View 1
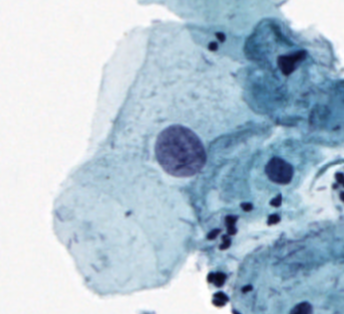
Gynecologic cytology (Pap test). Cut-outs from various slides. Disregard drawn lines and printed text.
Seen here: intermediate squamous cell(s) (category: normal cellular component).
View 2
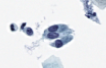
Interpretation: endocervical glandular cell(s).
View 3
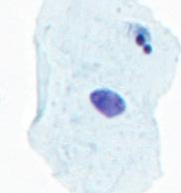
Read as intermediate squamous cell(s).
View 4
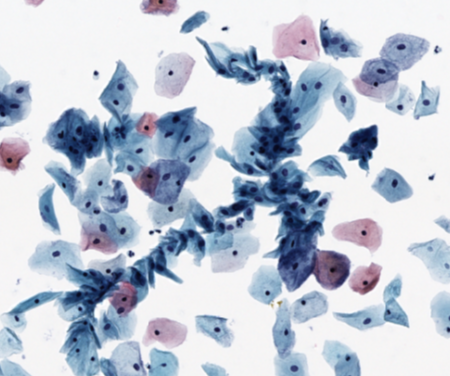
The finding here is fungal organisms morphologically consistent with Candida spp.